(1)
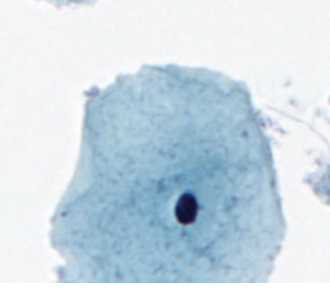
Cervical cytology, Papanicolaou stain.
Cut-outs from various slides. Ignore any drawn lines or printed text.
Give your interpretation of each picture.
Superficial squamous cell(s).
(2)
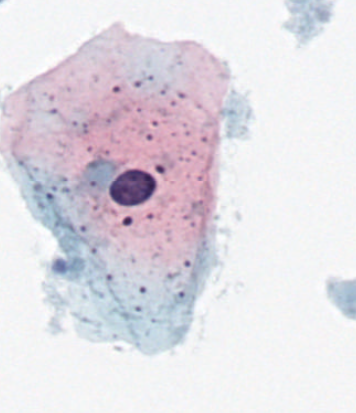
Interpretation: superficial squamous cell(s).
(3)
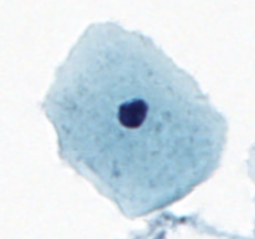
Superficial squamous cell(s).
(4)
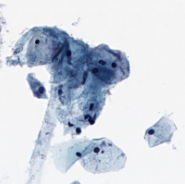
Interpretation: shift in flora suggestive of bacterial vaginosis.
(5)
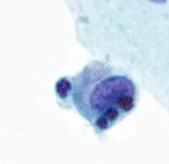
HSIL. Category: epithelial cell abnormality, squamous.
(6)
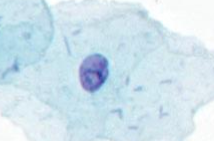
Read as intermediate squamous cell(s).